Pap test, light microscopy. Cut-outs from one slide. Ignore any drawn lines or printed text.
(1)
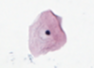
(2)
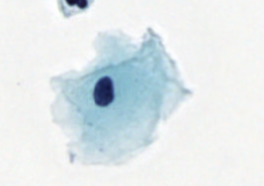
{"image_1": "superficial squamous cell(s)", "image_2": "intermediate squamous cell(s)"}